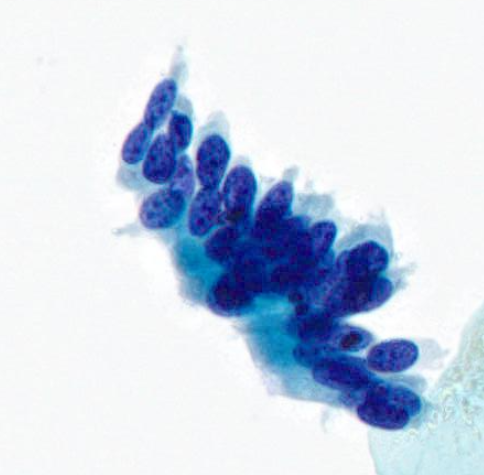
Pap test, light microscopy.
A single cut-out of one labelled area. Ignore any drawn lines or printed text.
This shows endocervical glandular cell(s).